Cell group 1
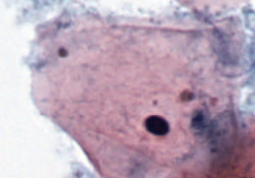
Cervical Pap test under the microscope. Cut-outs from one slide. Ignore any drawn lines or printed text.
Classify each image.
Superficial squamous cell(s).
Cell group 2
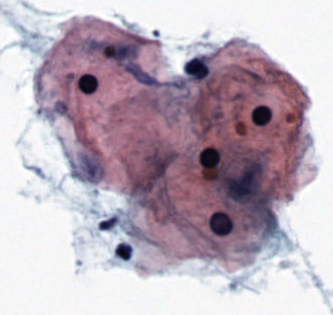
Interpretation: superficial squamous cell(s).
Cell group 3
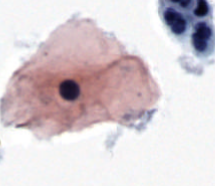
Superficial squamous cell(s). Category: normal cellular component.
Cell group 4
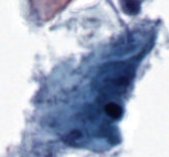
Intermediate squamous cell(s).
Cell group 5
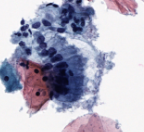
This shows endocervical glandular cell(s).
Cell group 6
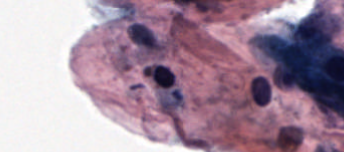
The finding here is superficial squamous cell(s).
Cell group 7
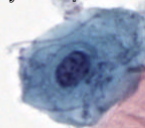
Read as intermediate squamous cell(s).
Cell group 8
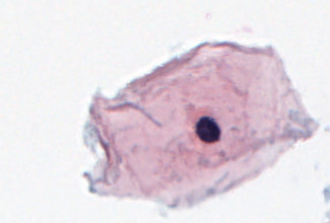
Seen here: superficial squamous cell(s) (category: normal cellular component).